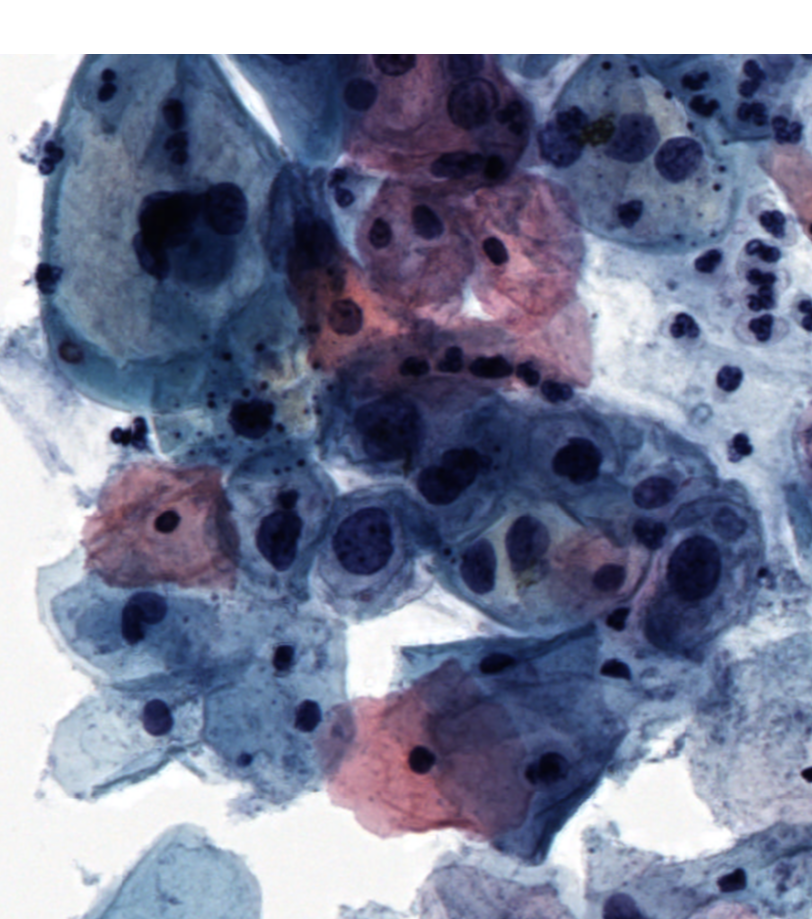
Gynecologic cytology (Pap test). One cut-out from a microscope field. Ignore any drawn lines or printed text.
This shows low-grade squamous intraepithelial lesion (LSIL).